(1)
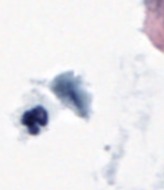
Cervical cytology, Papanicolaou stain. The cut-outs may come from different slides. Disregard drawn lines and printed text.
Seen here: Trichomonas vaginalis (category: organism).
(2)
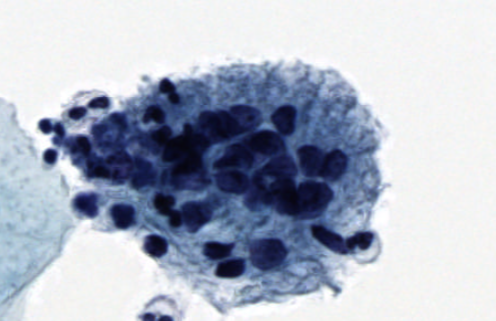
Endocervical cell(s). Category: normal cellular component.
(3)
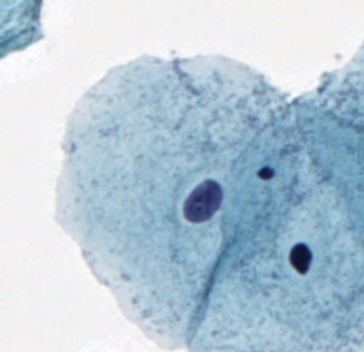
This shows intermediate squamous cell(s).
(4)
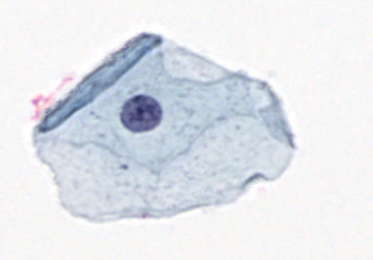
The finding here is intermediate squamous cell(s).
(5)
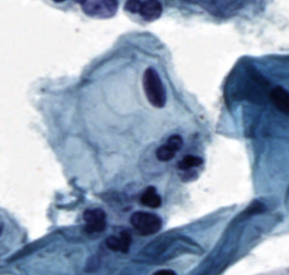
Intermediate squamous cell(s). Category: normal cellular component.